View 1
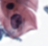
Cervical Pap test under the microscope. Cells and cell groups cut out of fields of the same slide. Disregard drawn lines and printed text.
Finding: atypical squamous cells of undetermined significance (ASC-US)
Category: epithelial cell abnormality, squamous
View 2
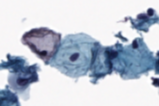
Finding: superficial squamous cell(s)
Category: normal cellular component
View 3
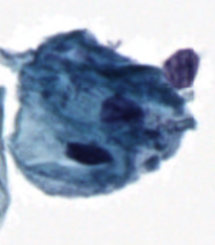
Finding: squamous metaplasia
Category: non-neoplastic finding
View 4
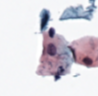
Finding: atypical squamous cells of undetermined significance (ASC-US)
Category: epithelial cell abnormality, squamous
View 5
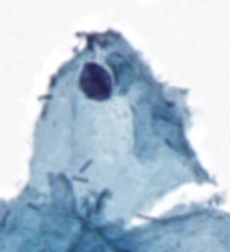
Finding: superficial squamous cell(s)
Category: normal cellular component
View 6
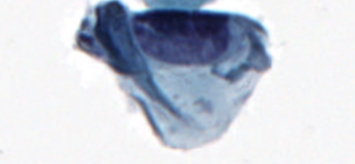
Finding: atypical squamous cells of undetermined significance (ASC-US)
Category: epithelial cell abnormality, squamous